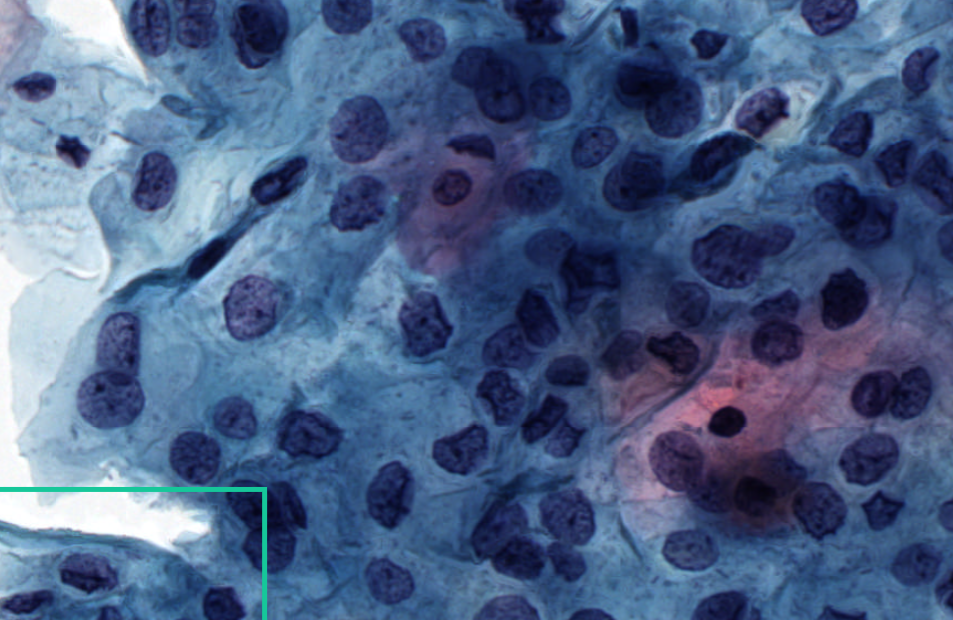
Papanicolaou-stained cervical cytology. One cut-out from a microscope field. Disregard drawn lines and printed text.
Interpretation: LSIL.